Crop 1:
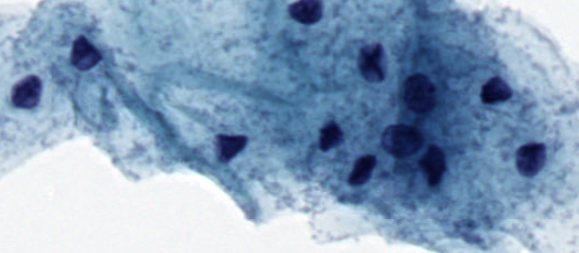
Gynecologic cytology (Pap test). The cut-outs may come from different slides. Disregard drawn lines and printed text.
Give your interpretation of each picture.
Superficial squamous cell(s).
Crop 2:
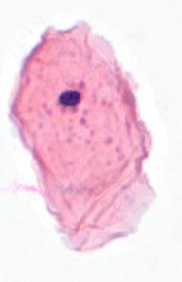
This shows superficial squamous cell(s).
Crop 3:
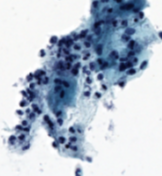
The finding here is neutrophil(s).
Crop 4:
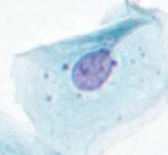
Seen here: intermediate squamous cell(s) (category: normal cellular component).
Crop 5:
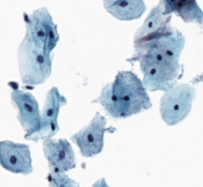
Seen here: intermediate squamous cell(s) (category: normal cellular component).
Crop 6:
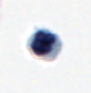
Read as neutrophil(s).